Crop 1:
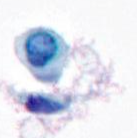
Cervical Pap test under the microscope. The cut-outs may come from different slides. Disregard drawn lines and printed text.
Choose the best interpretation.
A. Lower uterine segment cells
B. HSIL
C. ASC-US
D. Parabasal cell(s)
B. HSIL
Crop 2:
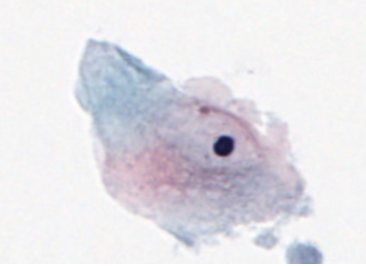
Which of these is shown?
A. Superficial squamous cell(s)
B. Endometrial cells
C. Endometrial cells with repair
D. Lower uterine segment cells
A. Superficial squamous cell(s)